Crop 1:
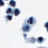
Cervical cytology, Papanicolaou stain.
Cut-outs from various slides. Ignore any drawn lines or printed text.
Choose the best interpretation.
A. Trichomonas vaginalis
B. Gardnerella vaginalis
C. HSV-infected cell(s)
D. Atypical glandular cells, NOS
A. Trichomonas vaginalis
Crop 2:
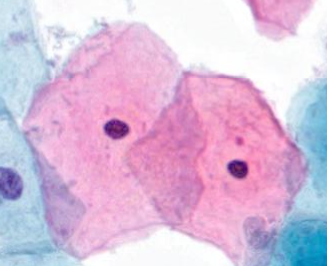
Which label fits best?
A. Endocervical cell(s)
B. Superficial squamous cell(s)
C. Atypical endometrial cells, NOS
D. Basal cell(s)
B. Superficial squamous cell(s)